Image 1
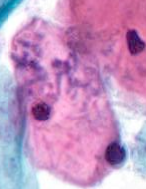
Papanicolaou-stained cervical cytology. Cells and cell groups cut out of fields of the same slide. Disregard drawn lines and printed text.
Finding: superficial squamous cell(s)
Category: normal cellular component
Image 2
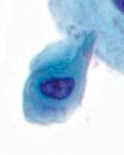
Finding: ASC-H
Category: epithelial cell abnormality, squamous
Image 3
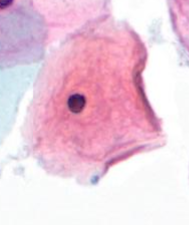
Finding: superficial squamous cell(s)
Category: normal cellular component
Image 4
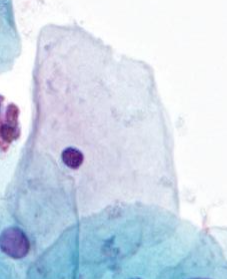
Finding: superficial squamous cell(s)
Category: normal cellular component
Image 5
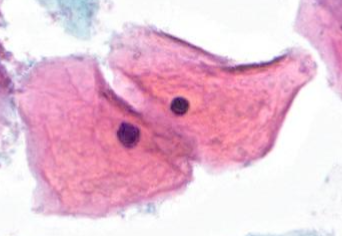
Finding: superficial squamous cell(s)
Category: normal cellular component
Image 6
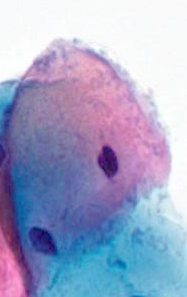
Finding: superficial squamous cell(s)
Category: normal cellular component